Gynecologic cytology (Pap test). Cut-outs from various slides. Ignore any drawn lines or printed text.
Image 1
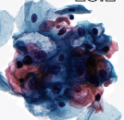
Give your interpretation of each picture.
Interpretation: LSIL.
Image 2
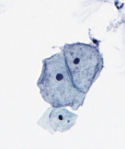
Read as Gardnerella vaginalis.
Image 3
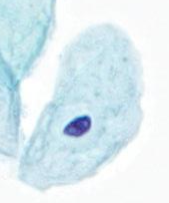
Intermediate squamous cell(s). Category: normal cellular component.
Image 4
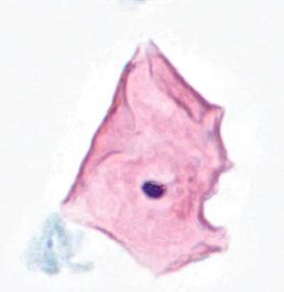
Interpretation: superficial squamous cell(s).
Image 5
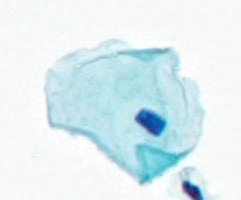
This shows intermediate squamous cell(s).
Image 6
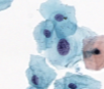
ASC-US.
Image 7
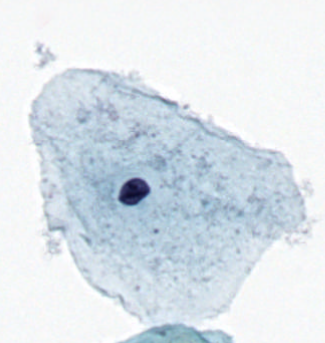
This shows superficial squamous cell(s).
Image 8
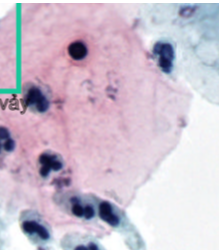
Superficial squamous cell(s). Category: normal cellular component.